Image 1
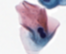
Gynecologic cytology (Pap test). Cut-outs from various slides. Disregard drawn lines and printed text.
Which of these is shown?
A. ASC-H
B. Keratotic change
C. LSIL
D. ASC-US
D. ASC-US
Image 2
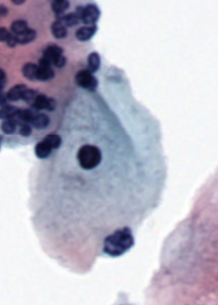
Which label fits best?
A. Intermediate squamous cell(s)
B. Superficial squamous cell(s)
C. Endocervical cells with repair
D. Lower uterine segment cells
B. Superficial squamous cell(s)